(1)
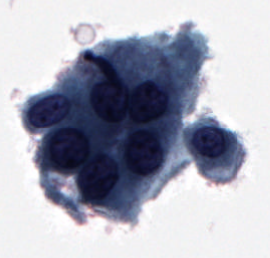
Pap test, light microscopy.
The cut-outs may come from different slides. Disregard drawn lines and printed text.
Read as atypical endocervical cells, not otherwise specified.
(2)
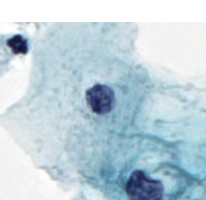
Intermediate squamous cell(s). Category: normal cellular component.
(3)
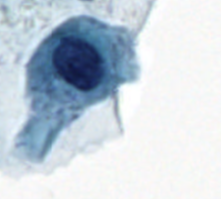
LSIL.
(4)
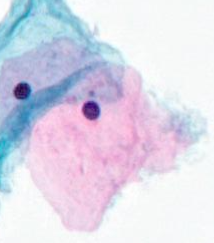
Read as superficial squamous cell(s).
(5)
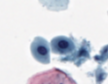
This shows parabasal cell(s).